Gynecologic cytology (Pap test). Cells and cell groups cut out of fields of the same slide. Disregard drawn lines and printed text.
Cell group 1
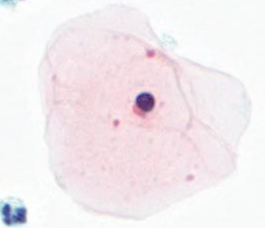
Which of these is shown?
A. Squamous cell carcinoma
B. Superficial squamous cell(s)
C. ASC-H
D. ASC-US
B. Superficial squamous cell(s)
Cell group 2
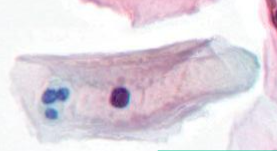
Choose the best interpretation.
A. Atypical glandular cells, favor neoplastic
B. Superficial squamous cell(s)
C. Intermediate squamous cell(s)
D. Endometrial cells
B. Superficial squamous cell(s)
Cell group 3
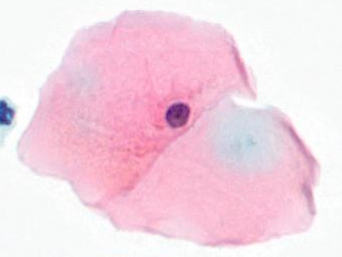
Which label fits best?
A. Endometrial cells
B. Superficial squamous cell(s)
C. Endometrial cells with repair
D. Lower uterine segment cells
B. Superficial squamous cell(s)